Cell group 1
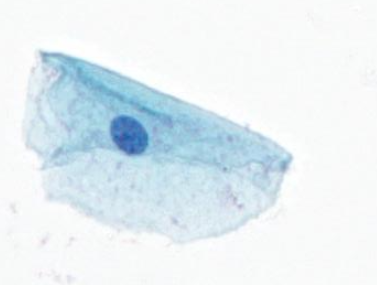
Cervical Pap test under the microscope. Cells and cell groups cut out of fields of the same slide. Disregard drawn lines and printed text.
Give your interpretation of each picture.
Read as intermediate squamous cell(s).
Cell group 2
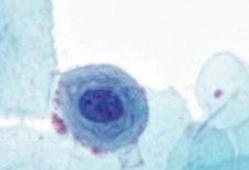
The finding here is squamous metaplasia.
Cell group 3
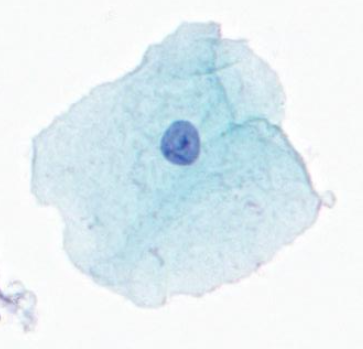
Read as intermediate squamous cell(s).